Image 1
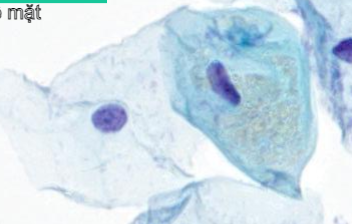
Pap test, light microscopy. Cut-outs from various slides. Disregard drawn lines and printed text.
Low-grade squamous intraepithelial lesion (LSIL).
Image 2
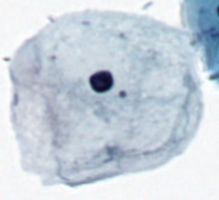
Interpretation: superficial squamous cell(s).
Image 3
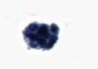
The finding here is atypical endocervical cells, NOS.
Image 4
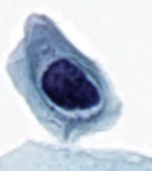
The finding here is HSIL.
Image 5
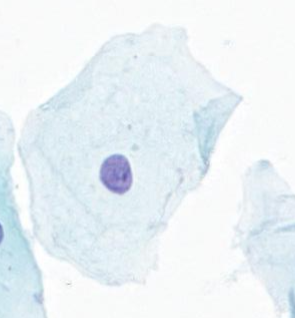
This shows intermediate squamous cell(s).